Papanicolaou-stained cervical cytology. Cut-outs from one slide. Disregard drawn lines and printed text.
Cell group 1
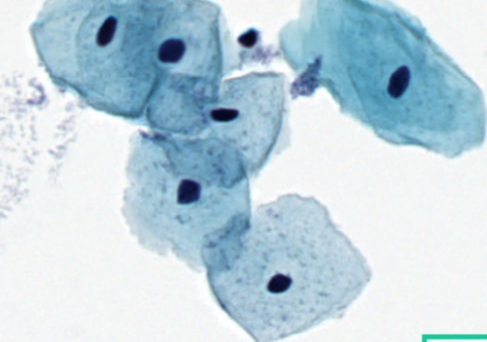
Read as superficial squamous cell(s).
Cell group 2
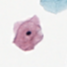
The finding here is superficial squamous cell(s).
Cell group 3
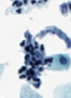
This shows neutrophil(s).